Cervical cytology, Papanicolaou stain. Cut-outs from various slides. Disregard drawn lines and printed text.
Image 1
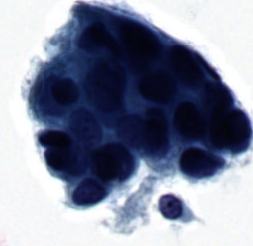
Finding: HSIL
Category: epithelial cell abnormality, squamous
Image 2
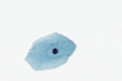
Finding: superficial squamous cell(s)
Category: normal cellular component
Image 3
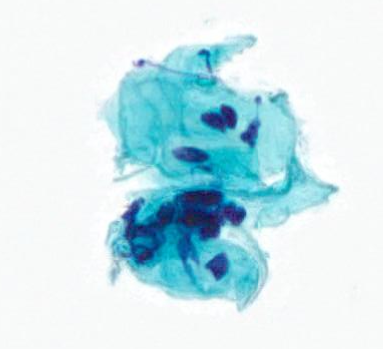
Finding: intermediate squamous cell(s)
Category: normal cellular component
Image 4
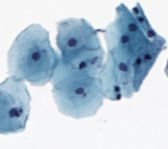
Finding: intermediate squamous cell(s)
Category: normal cellular component
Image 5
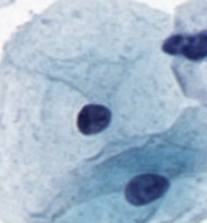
Finding: intermediate squamous cell(s)
Category: normal cellular component
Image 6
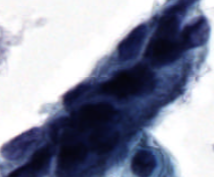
Finding: endometrial cells
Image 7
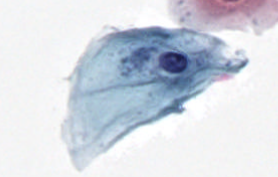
Finding: intermediate squamous cell(s)
Category: normal cellular component
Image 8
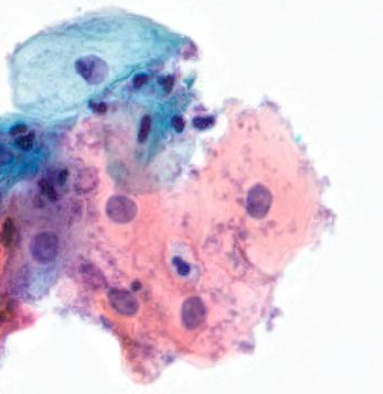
Finding: keratotic change
Category: non-neoplastic finding